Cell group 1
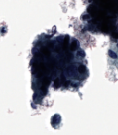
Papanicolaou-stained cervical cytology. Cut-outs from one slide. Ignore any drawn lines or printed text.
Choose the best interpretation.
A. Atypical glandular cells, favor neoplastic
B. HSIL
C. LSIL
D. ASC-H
B. HSIL
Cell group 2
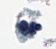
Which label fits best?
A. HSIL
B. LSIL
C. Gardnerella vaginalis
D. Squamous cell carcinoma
A. HSIL
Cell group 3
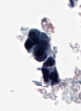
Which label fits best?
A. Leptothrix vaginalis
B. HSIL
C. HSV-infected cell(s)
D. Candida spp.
B. HSIL